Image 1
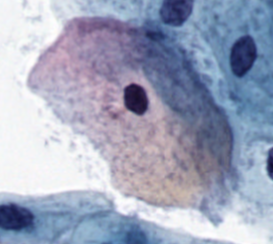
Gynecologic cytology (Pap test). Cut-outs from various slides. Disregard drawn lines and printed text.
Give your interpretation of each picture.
Read as superficial squamous cell(s).
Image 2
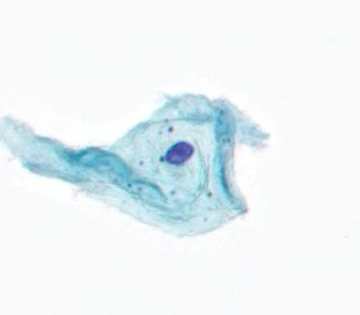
Intermediate squamous cell(s).
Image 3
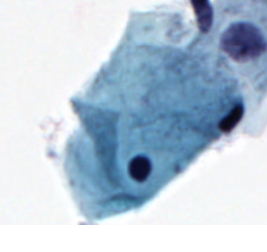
Superficial squamous cell(s).
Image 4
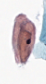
Superficial squamous cell(s).
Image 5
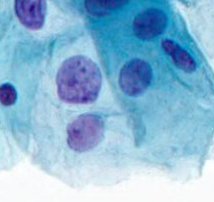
This shows atypical squamous cells of undetermined significance (ASC-US).